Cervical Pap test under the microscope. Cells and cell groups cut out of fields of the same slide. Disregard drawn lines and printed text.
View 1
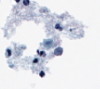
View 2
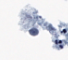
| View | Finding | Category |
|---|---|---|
| 1 | Trichomonas vaginalis | organism |
| 2 | Trichomonas vaginalis | organism |